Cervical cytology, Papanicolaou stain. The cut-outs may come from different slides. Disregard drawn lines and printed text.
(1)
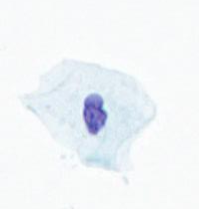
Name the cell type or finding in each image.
This shows ASC-US.
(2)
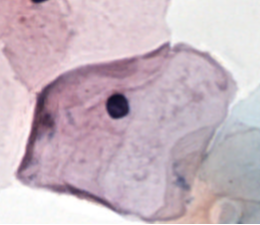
Interpretation: superficial squamous cell(s).
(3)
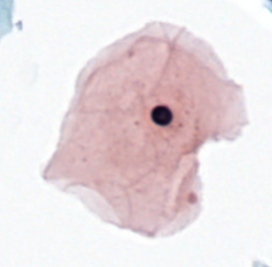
This shows superficial squamous cell(s).
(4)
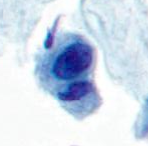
Atypical squamous cells, cannot exclude HSIL (ASC-H).